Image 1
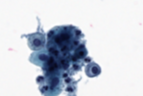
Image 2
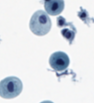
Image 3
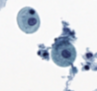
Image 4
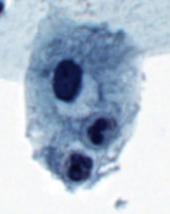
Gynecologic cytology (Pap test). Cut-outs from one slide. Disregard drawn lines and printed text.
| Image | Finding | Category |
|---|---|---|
| 1 | squamous metaplasia | non-neoplastic finding |
| 2 | squamous metaplasia | non-neoplastic finding |
| 3 | squamous metaplasia | non-neoplastic finding |
| 4 | squamous metaplasia | non-neoplastic finding |